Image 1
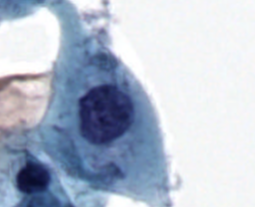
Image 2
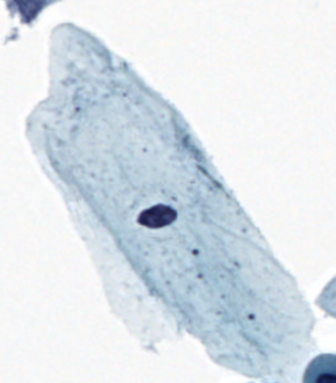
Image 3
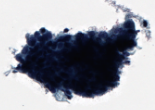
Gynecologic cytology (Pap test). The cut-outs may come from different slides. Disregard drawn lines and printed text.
Image 1: atypical squamous cells of undetermined significance (ASC-US)
Image 2: superficial squamous cell(s)
Image 3: atypical glandular cells, NOS